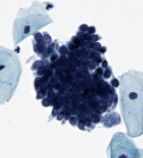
Pap test, light microscopy.
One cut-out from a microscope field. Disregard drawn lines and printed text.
Finding: endocervical cell(s)
Category: normal cellular component